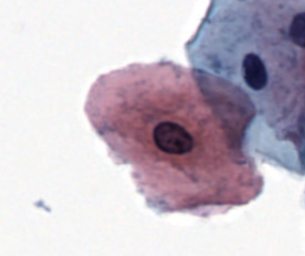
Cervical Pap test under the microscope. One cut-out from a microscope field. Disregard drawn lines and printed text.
Interpretation: superficial squamous cell(s).